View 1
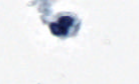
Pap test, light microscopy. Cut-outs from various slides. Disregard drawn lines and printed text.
Finding: polymorphonuclear neutrophil(s)
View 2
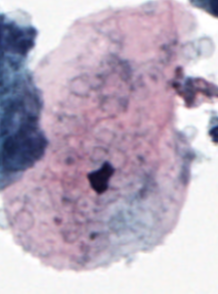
Finding: superficial squamous cell(s)
Category: normal cellular component
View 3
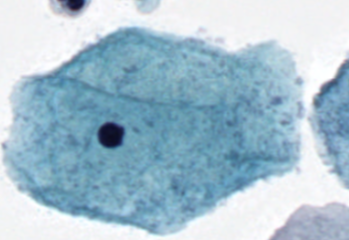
Finding: superficial squamous cell(s)
Category: normal cellular component
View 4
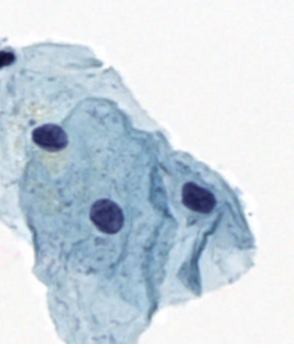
Finding: intermediate squamous cell(s)
Category: normal cellular component
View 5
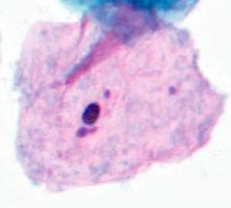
Finding: superficial squamous cell(s)
Category: normal cellular component
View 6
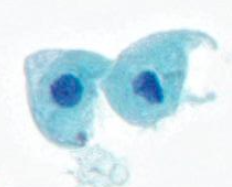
Finding: squamous metaplasia
Category: non-neoplastic finding
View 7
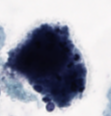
Finding: endocervical cell(s)
Category: normal cellular component
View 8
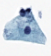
Finding: intermediate squamous cell(s)
Category: normal cellular component